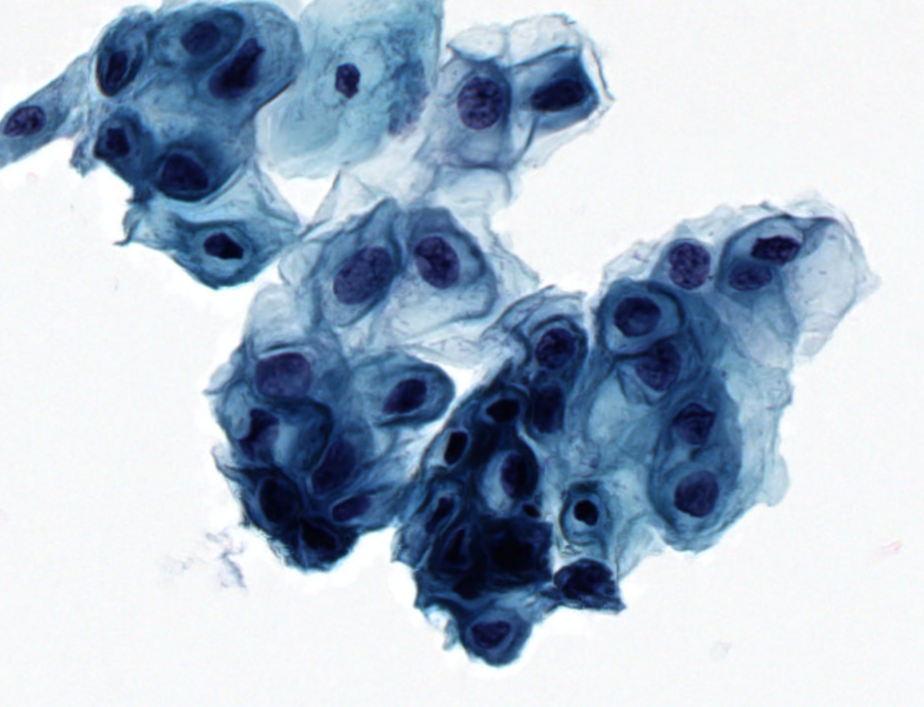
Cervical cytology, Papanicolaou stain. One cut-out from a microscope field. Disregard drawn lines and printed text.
The finding here is LSIL.